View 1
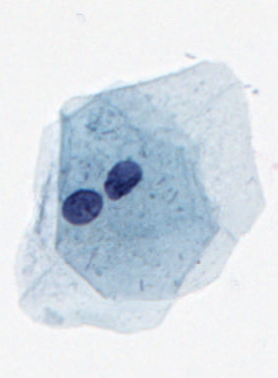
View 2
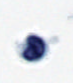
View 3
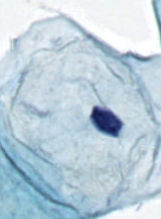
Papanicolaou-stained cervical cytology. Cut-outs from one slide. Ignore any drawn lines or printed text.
View 1: intermediate squamous cell(s)
View 2: lymphocyte(s)
View 3: intermediate squamous cell(s)